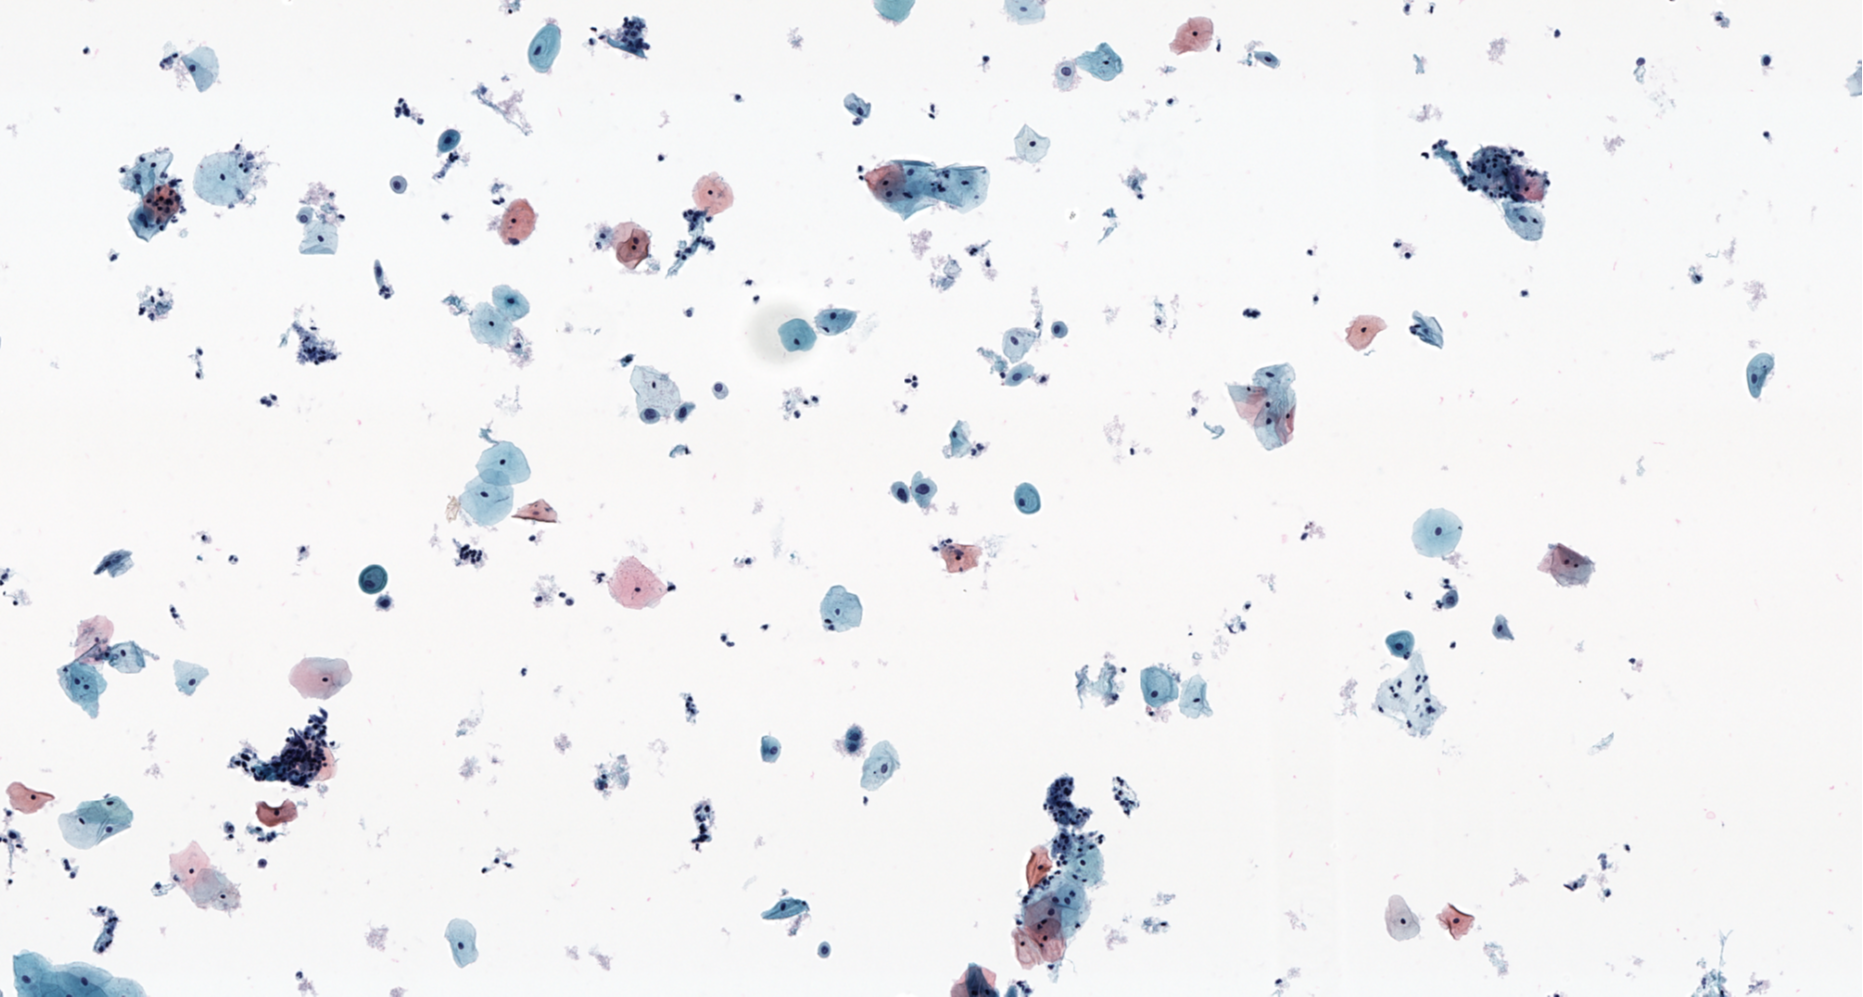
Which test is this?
Pap test, light microscopy.
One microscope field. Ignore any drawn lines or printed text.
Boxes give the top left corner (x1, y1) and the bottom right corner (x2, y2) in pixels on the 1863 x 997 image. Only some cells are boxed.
- x1=340, y1=119, x2=507, y2=215: parabasal cell(s)
- x1=539, y1=505, x2=761, y2=668: superficial squamous cell(s)
- x1=635, y1=390, x2=719, y2=442: high-grade squamous intraepithelial lesion (HSIL)
- x1=849, y1=428, x2=1034, y2=559: high-grade squamous intraepithelial lesion (HSIL)